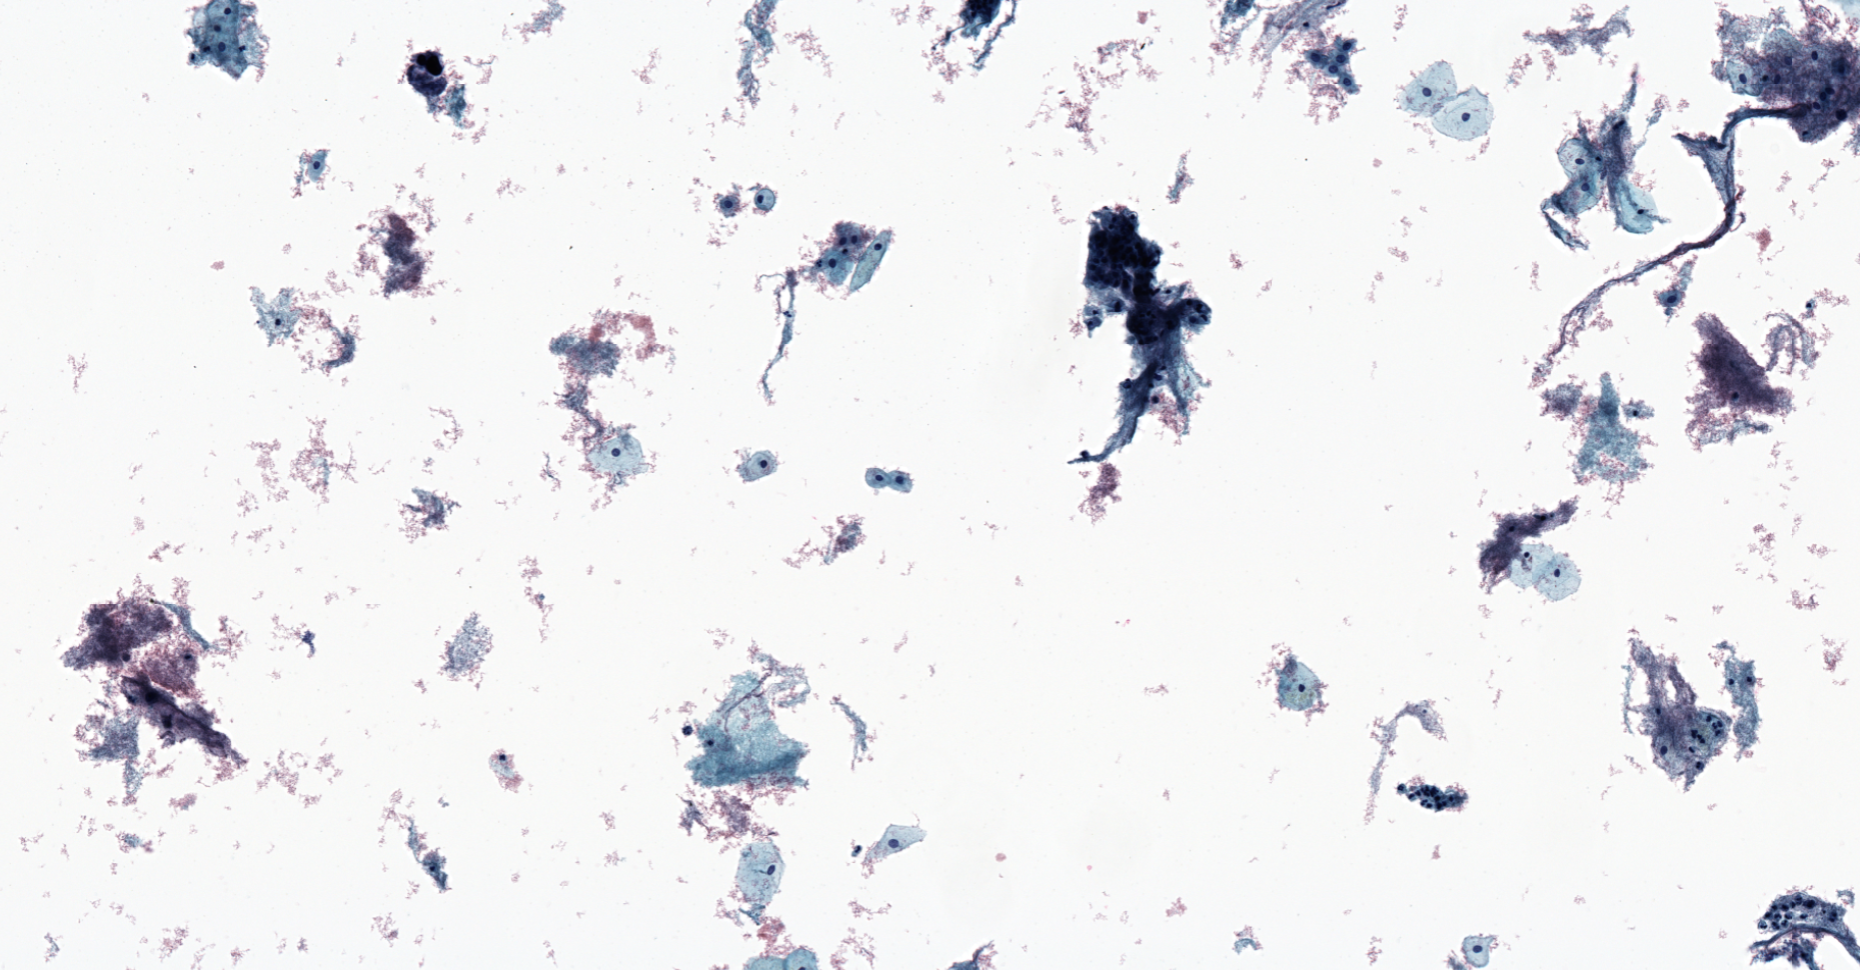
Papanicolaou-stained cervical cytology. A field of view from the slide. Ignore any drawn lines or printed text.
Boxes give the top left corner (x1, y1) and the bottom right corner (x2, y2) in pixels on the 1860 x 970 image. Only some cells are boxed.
- x1=694, y1=161, x2=784, y2=237: squamous metaplasia
- x1=841, y1=434, x2=977, y2=530: squamous metaplasia